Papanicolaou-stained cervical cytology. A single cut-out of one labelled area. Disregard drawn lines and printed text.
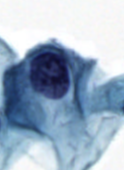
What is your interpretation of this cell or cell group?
Read as ASC-US.